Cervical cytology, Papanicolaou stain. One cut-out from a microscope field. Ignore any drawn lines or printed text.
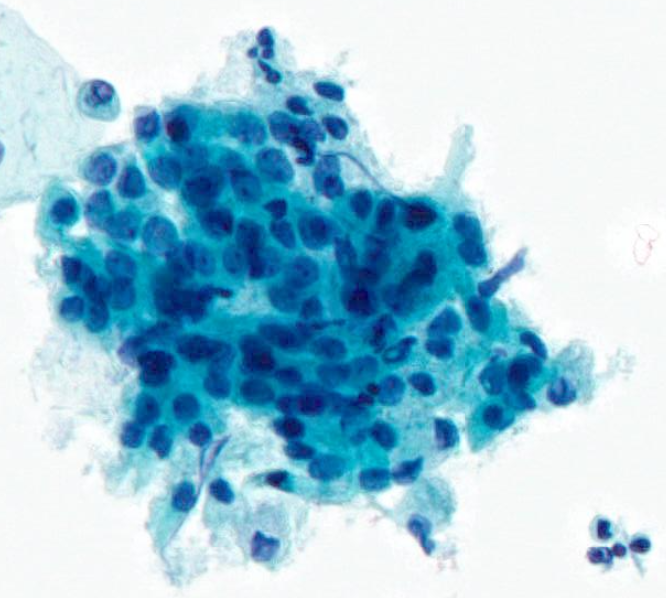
Read as squamous metaplasia.